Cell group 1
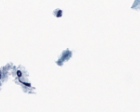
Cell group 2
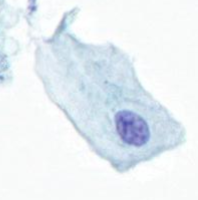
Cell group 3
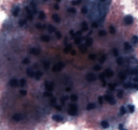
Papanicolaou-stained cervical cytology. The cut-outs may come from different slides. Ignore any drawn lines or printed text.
{"cell_group_1": "Trichomonas vaginalis", "cell_group_2": "intermediate squamous cell(s)", "cell_group_3": "Gardnerella vaginalis"}